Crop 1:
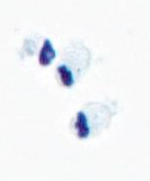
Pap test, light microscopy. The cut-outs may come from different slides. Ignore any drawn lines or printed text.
The finding here is neutrophil(s).
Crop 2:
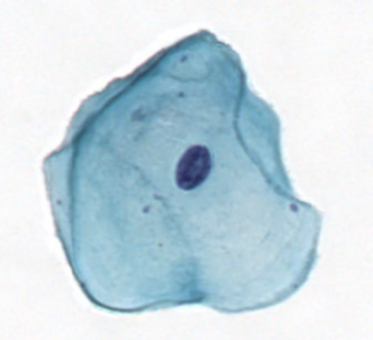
Read as intermediate squamous cell(s).
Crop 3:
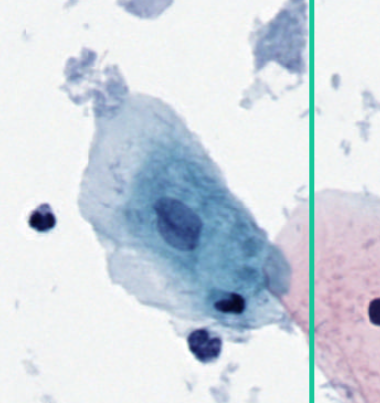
Seen here: intermediate squamous cell(s) (category: normal cellular component).
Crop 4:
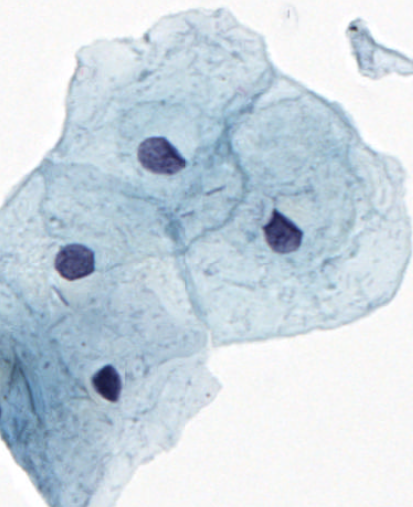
This shows intermediate squamous cell(s).
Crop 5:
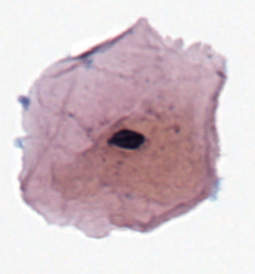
Seen here: superficial squamous cell(s) (category: normal cellular component).
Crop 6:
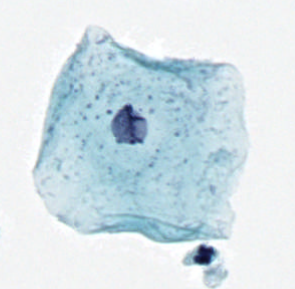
Read as intermediate squamous cell(s).